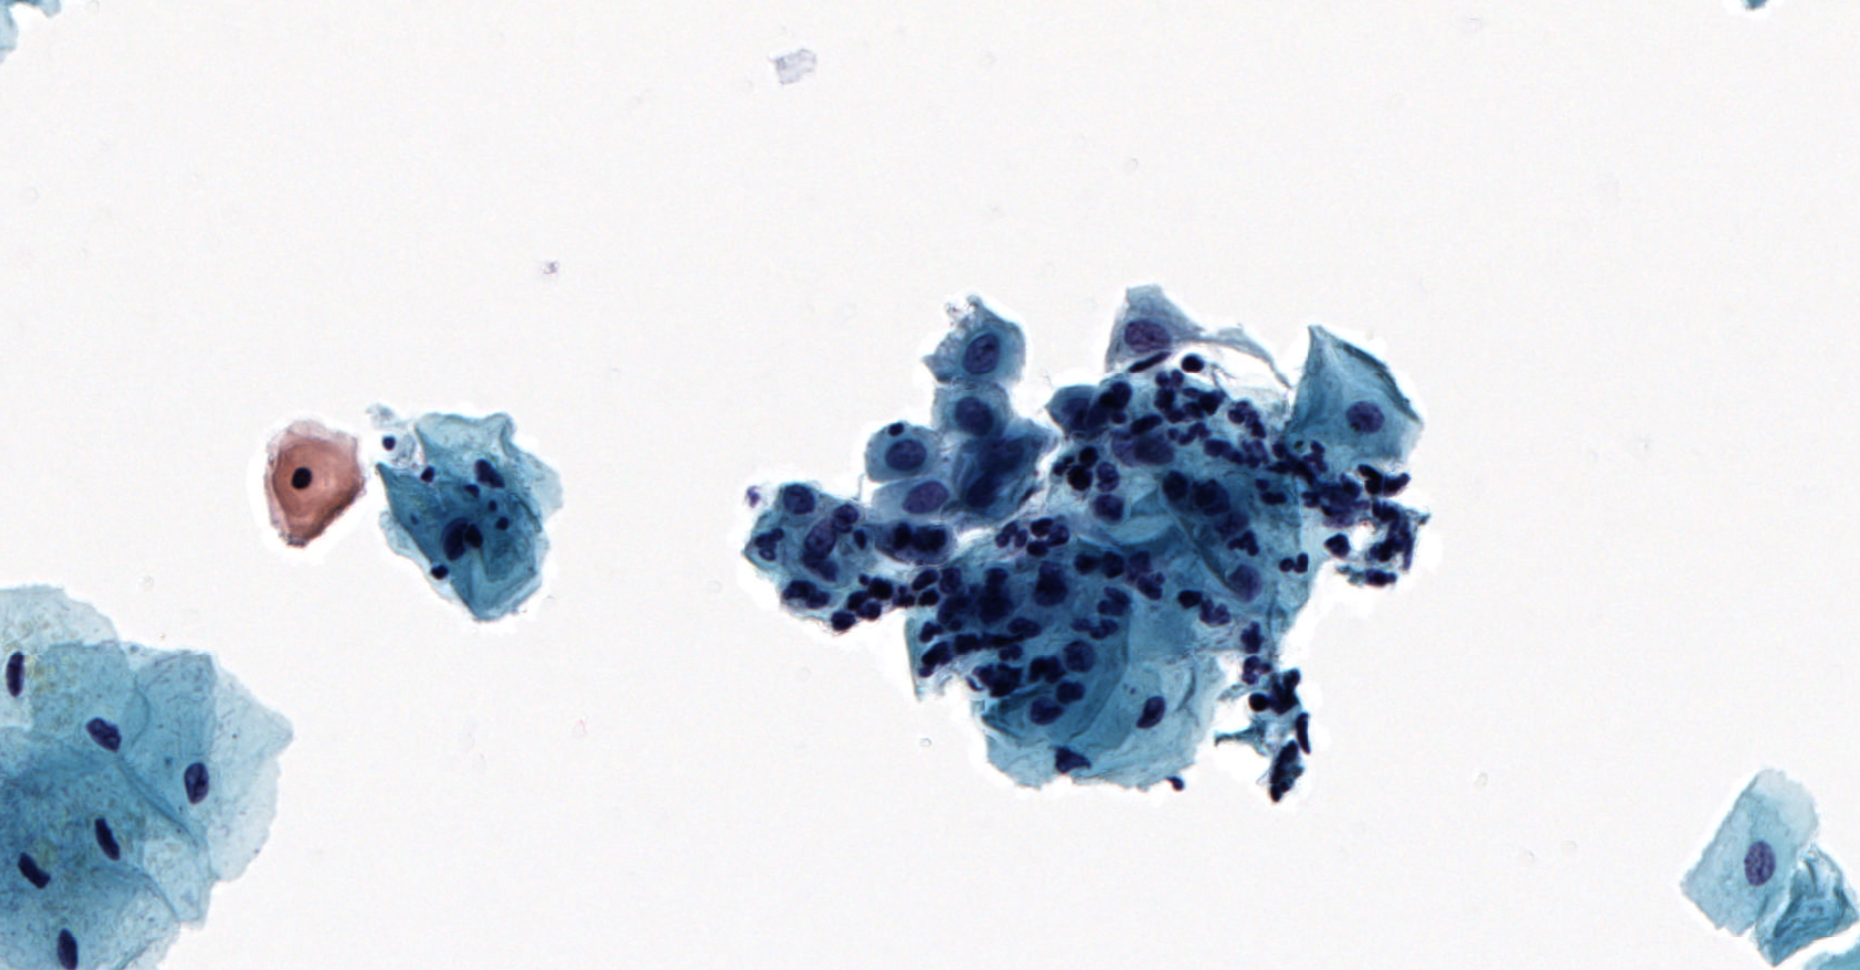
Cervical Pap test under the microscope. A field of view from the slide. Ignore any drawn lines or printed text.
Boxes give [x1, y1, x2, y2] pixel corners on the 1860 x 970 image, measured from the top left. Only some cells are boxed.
- [212, 388, 603, 683]: ASC-US
- [680, 263, 1487, 822]: atypical squamous cells, cannot exclude HSIL (ASC-H)
- [1628, 727, 1860, 970]: intermediate squamous cell(s)